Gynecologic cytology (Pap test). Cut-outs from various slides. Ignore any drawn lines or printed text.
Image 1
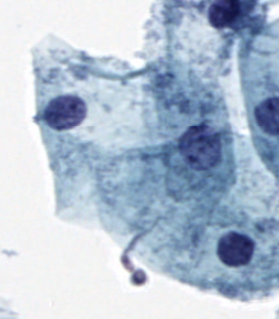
The finding here is Candida spp.
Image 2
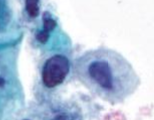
The finding here is low-grade squamous intraepithelial lesion (LSIL).
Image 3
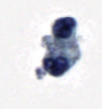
Interpretation: polymorphonuclear neutrophil(s).
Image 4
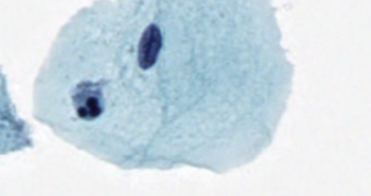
Intermediate squamous cell(s).